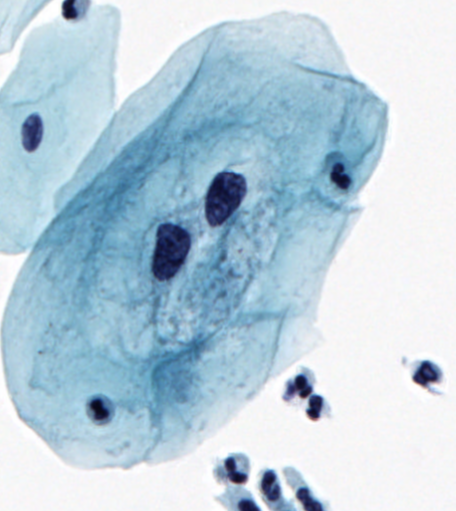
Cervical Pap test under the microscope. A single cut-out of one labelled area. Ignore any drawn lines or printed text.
Interpretation: atypical squamous cells of undetermined significance (ASC-US).